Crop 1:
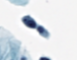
Papanicolaou-stained cervical cytology.
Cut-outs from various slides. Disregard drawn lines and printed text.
This shows endocervical cell(s).
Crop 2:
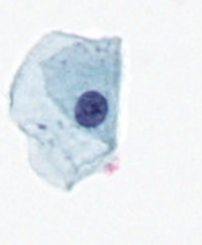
This shows intermediate squamous cell(s).
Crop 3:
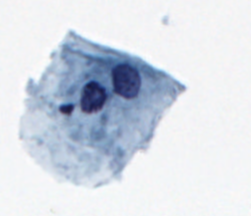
Intermediate squamous cell(s). Category: normal cellular component.
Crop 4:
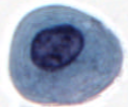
Seen here: parabasal cell(s) (category: normal cellular component).
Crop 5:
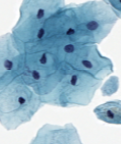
Intermediate squamous cell(s). Category: normal cellular component.
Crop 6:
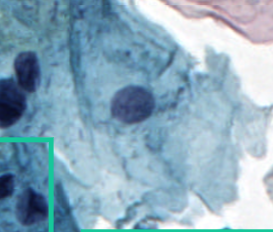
Intermediate squamous cell(s). Category: normal cellular component.
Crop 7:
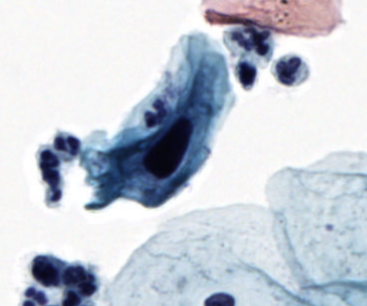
This shows LSIL.
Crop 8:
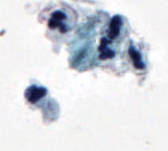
Neutrophil(s).